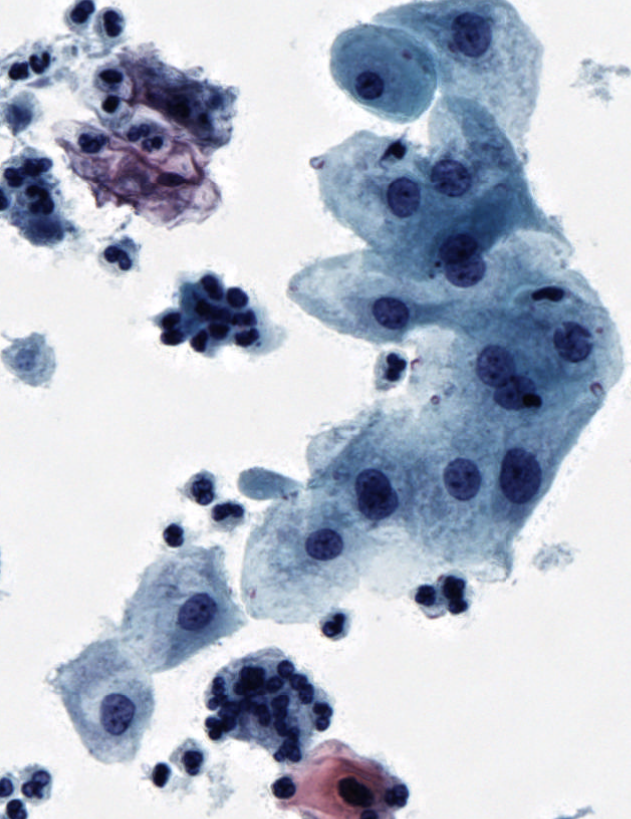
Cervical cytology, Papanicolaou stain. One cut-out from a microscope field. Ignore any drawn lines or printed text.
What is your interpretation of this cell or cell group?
Read as squamous metaplasia.